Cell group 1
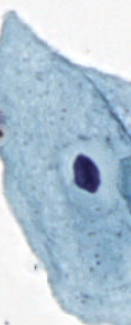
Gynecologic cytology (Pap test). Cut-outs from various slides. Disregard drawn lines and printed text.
Finding: intermediate squamous cell(s)
Category: normal cellular component
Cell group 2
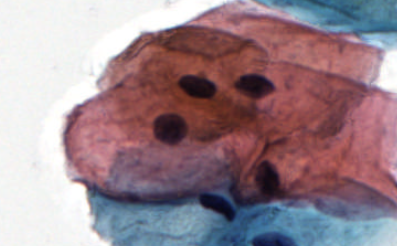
Finding: intermediate squamous cell(s)
Category: normal cellular component
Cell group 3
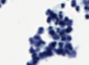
Finding: polymorphonuclear neutrophil(s)
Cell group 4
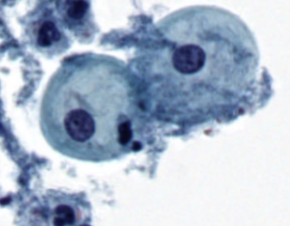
Finding: squamous metaplasia
Category: non-neoplastic finding
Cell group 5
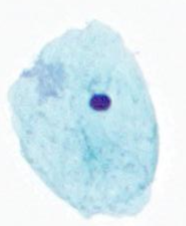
Finding: intermediate squamous cell(s)
Category: normal cellular component